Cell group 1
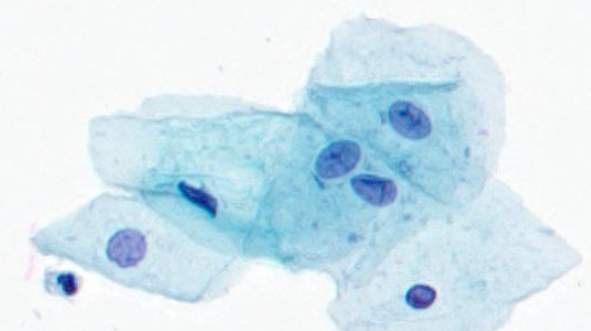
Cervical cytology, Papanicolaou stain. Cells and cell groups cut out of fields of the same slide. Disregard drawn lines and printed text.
The finding here is intermediate squamous cell(s).
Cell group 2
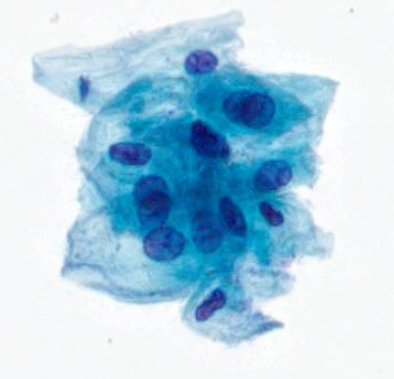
Intermediate squamous cell(s).
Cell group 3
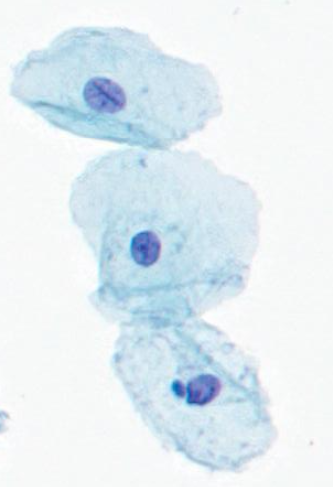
Interpretation: intermediate squamous cell(s).
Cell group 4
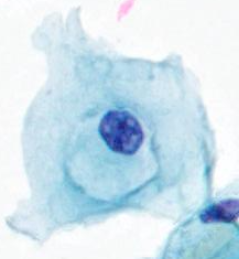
ASC-US. Category: epithelial cell abnormality, squamous.
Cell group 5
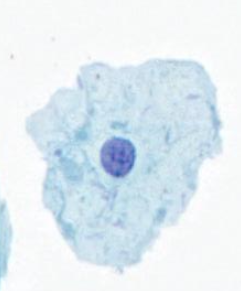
The finding here is intermediate squamous cell(s).